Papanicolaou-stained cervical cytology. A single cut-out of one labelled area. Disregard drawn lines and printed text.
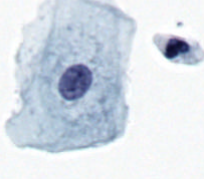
Interpretation: intermediate squamous cell(s).